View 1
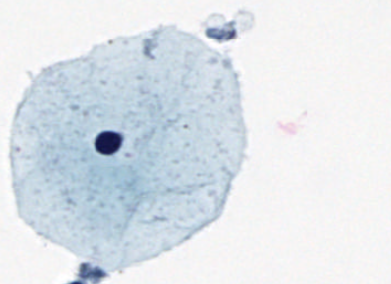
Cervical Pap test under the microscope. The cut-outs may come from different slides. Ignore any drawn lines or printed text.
{"finding": "superficial squamous cell(s)", "category": "normal cellular component"}
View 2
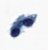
{"finding": "LSIL", "category": "epithelial cell abnormality, squamous"}
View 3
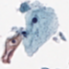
{"finding": "superficial squamous cell(s)", "category": "normal cellular component"}
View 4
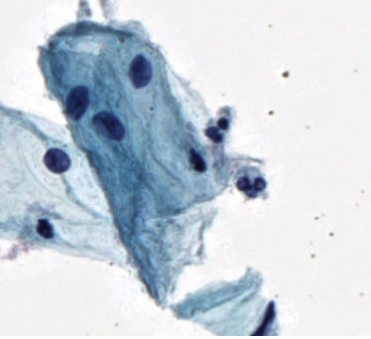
{"finding": "intermediate squamous cell(s)", "category": "normal cellular component"}
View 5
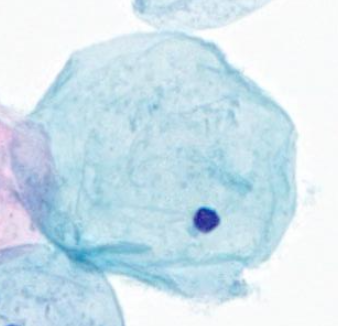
{"finding": "superficial squamous cell(s)", "category": "normal cellular component"}